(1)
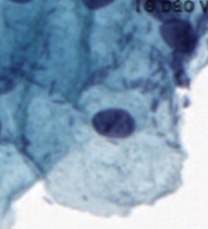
Cervical Pap test under the microscope.
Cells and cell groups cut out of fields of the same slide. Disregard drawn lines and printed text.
This shows intermediate squamous cell(s).
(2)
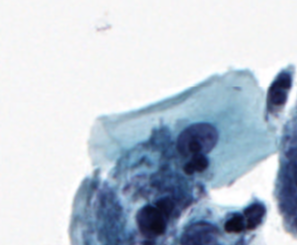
This shows intermediate squamous cell(s).
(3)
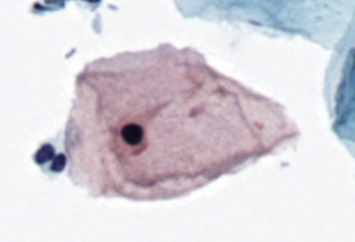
The finding here is superficial squamous cell(s).
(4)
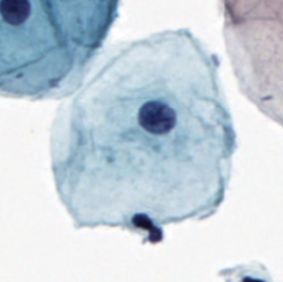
The finding here is intermediate squamous cell(s).
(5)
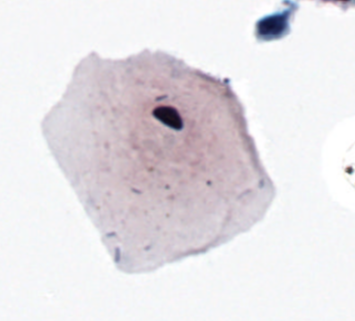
This shows superficial squamous cell(s).
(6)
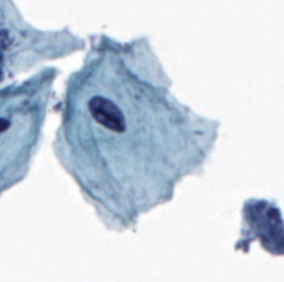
The finding here is intermediate squamous cell(s).